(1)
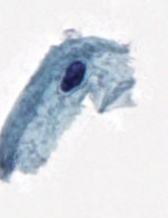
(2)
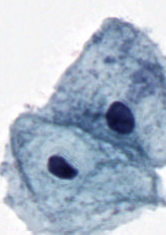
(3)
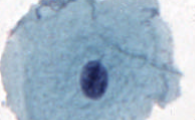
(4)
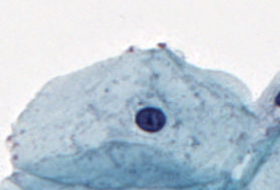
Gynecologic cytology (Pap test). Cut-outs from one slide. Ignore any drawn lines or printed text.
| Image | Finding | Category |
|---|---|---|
| 1 | intermediate squamous cell(s) | normal cellular component |
| 2 | intermediate squamous cell(s) | normal cellular component |
| 3 | intermediate squamous cell(s) | normal cellular component |
| 4 | intermediate squamous cell(s) | normal cellular component |